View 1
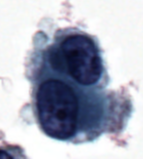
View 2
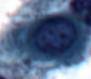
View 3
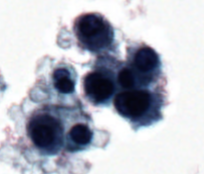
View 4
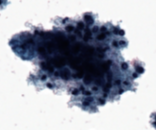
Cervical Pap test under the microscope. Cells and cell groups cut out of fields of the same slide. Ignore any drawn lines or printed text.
View 1: atypical glandular cells, NOS
View 2: endocervical cells with repair
View 3: histiocyte(s)
View 4: neutrophil(s)